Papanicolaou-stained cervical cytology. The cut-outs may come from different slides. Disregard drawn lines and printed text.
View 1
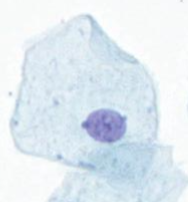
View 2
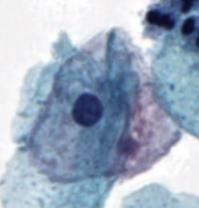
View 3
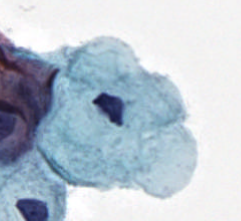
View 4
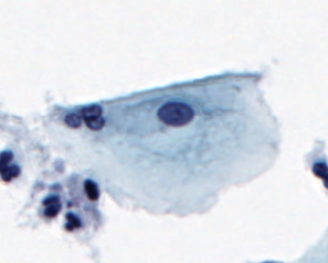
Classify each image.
View 1: intermediate squamous cell(s)
View 2: intermediate squamous cell(s)
View 3: intermediate squamous cell(s)
View 4: intermediate squamous cell(s)